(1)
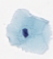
Gynecologic cytology (Pap test).
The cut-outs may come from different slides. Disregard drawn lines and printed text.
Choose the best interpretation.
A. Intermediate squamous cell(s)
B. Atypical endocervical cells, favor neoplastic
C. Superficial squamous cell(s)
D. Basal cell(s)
C. Superficial squamous cell(s)
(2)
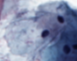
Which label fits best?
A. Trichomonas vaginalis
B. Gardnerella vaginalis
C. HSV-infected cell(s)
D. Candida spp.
B. Gardnerella vaginalis
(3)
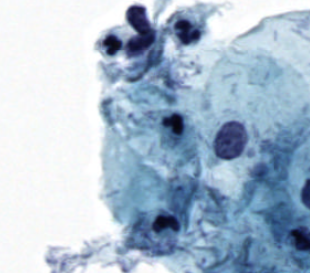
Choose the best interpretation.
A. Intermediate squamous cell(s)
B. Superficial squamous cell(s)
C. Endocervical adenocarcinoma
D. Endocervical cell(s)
A. Intermediate squamous cell(s)